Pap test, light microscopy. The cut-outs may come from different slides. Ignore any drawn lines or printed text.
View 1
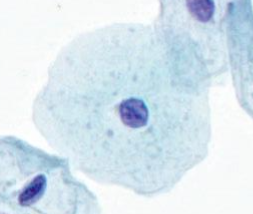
{"finding": "intermediate squamous cell(s)", "category": "normal cellular component"}
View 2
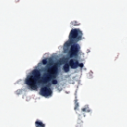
{"finding": "HSIL", "category": "epithelial cell abnormality, squamous"}
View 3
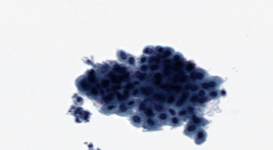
{"finding": "parabasal cell(s)", "category": "normal cellular component"}
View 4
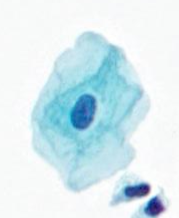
{"finding": "intermediate squamous cell(s)", "category": "normal cellular component"}
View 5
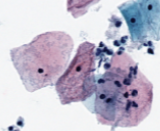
{"finding": "superficial squamous cell(s)", "category": "normal cellular component"}
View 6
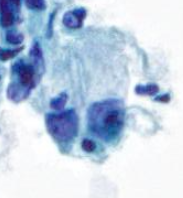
{"finding": "endocervical cell(s)", "category": "normal cellular component"}